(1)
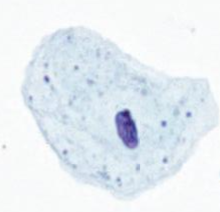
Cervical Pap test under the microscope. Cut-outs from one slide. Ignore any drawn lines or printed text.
Intermediate squamous cell(s). Category: normal cellular component.
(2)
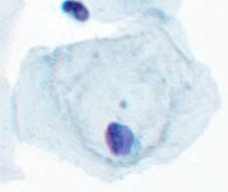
The finding here is intermediate squamous cell(s).
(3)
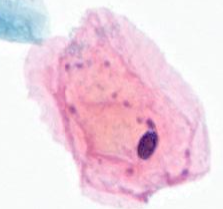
The finding here is superficial squamous cell(s).
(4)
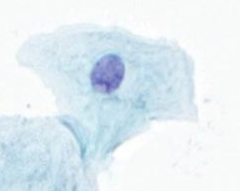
Intermediate squamous cell(s). Category: normal cellular component.
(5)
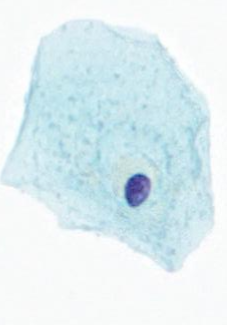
The finding here is intermediate squamous cell(s).
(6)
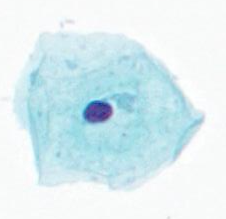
The finding here is intermediate squamous cell(s).
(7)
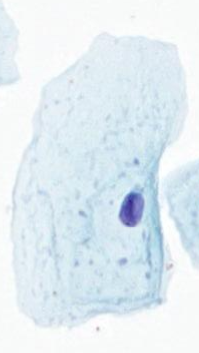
The finding here is intermediate squamous cell(s).
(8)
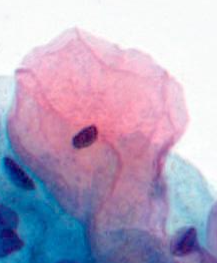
The finding here is superficial squamous cell(s).